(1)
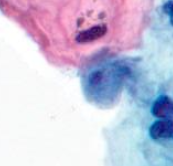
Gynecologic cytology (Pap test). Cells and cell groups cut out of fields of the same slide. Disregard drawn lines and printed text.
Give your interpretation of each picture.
This shows Trichomonas vaginalis.
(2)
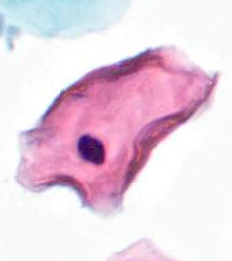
Superficial squamous cell(s). Category: normal cellular component.
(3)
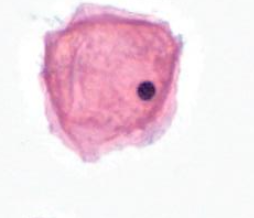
This shows superficial squamous cell(s).
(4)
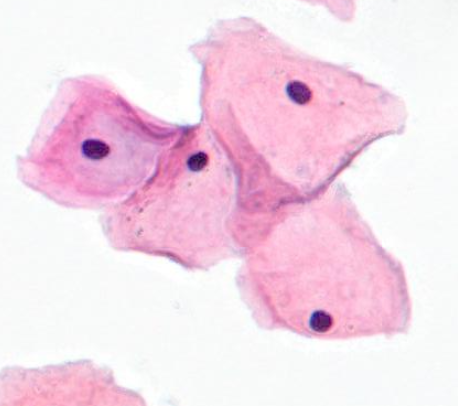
Superficial squamous cell(s).